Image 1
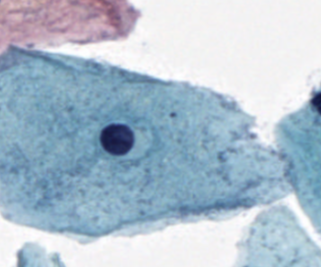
Cervical Pap test under the microscope.
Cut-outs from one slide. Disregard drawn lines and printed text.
Read as intermediate squamous cell(s).
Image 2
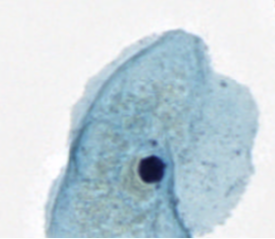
Superficial squamous cell(s).
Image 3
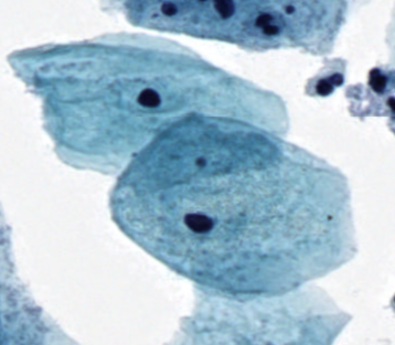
The finding here is superficial squamous cell(s).
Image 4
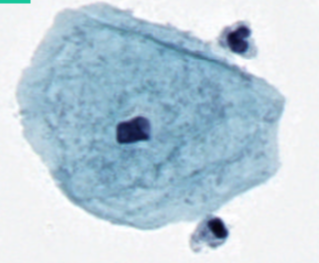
This shows superficial squamous cell(s).